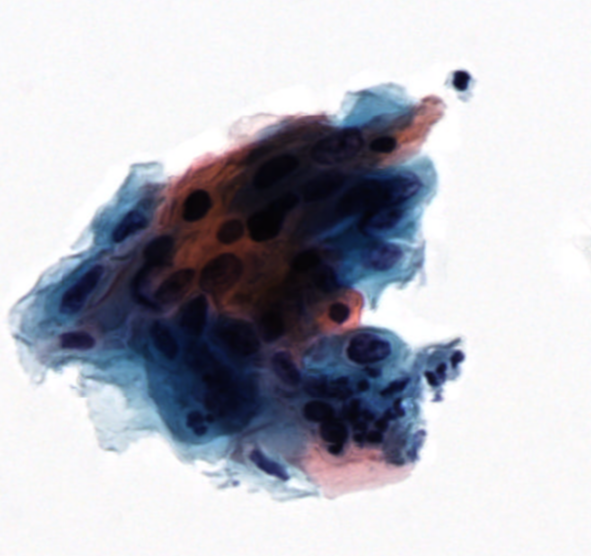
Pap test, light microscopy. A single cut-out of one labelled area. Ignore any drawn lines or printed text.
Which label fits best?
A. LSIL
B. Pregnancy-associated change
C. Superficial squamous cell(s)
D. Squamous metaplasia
A. LSIL